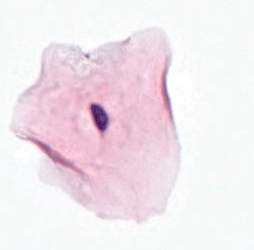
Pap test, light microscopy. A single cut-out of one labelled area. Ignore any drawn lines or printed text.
Superficial squamous cell(s). Category: normal cellular component.